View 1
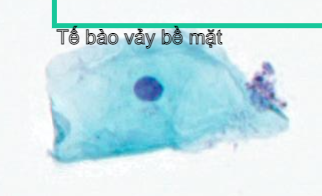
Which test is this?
Cervical Pap test under the microscope.
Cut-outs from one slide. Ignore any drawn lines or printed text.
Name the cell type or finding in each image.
Intermediate squamous cell(s).
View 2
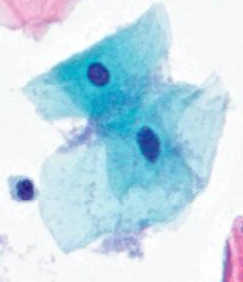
This shows intermediate squamous cell(s).
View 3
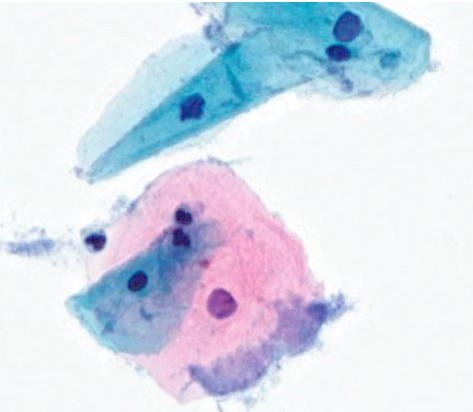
This shows superficial squamous cell(s).
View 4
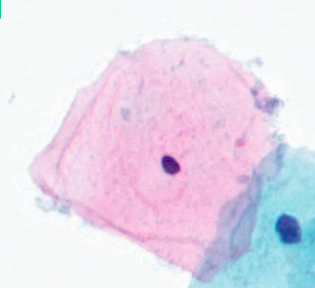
Superficial squamous cell(s). Category: normal cellular component.